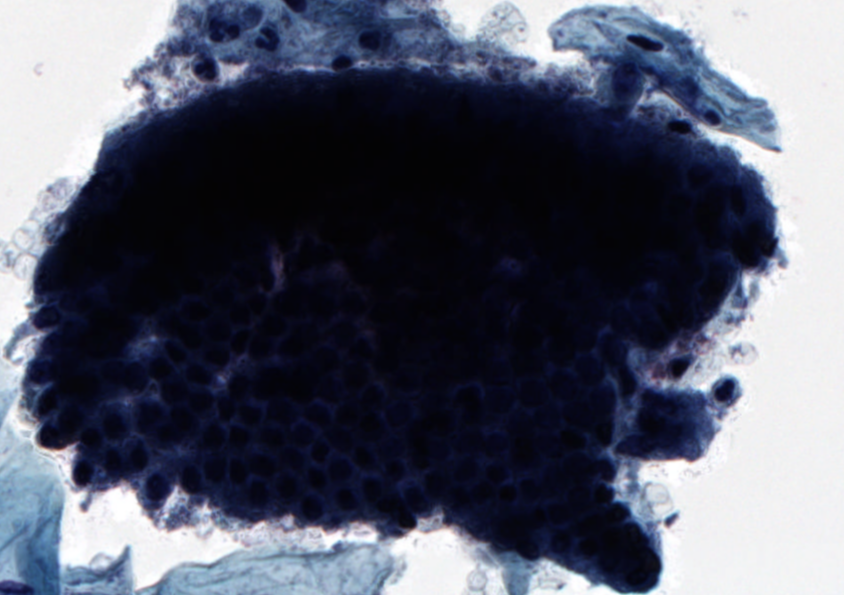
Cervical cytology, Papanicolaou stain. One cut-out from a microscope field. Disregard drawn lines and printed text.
{"finding": "endocervical cell(s)", "category": "normal cellular component"}